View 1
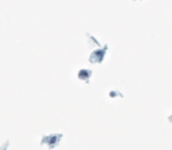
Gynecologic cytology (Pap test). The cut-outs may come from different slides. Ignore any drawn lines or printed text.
Trichomonas vaginalis.
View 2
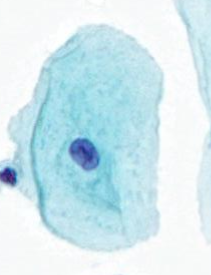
Interpretation: intermediate squamous cell(s).
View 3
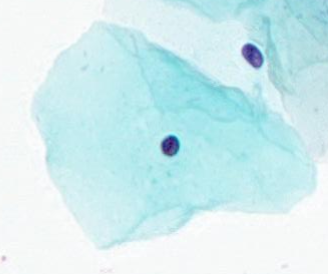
Seen here: superficial squamous cell(s) (category: normal cellular component).
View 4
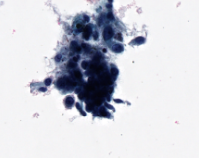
Atypical squamous cells, cannot exclude HSIL (ASC-H). Category: epithelial cell abnormality, squamous.